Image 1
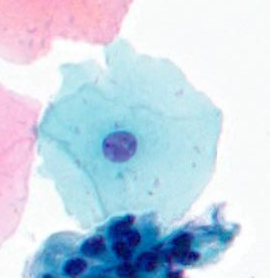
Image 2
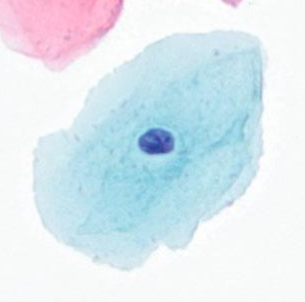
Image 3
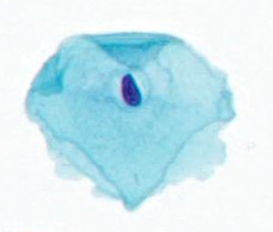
Cervical cytology, Papanicolaou stain.
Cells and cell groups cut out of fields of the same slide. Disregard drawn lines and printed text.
Image 1: intermediate squamous cell(s)
Image 2: intermediate squamous cell(s)
Image 3: superficial squamous cell(s)